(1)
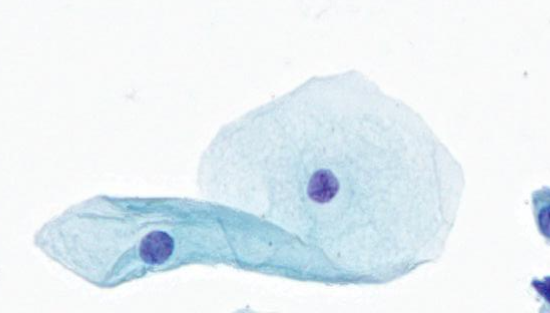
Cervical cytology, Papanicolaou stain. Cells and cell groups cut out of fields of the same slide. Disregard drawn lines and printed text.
{"finding": "intermediate squamous cell(s)", "category": "normal cellular component"}
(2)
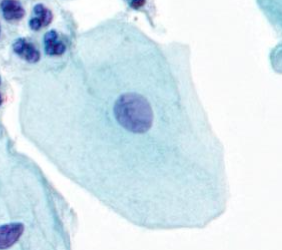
{"finding": "intermediate squamous cell(s)", "category": "normal cellular component"}
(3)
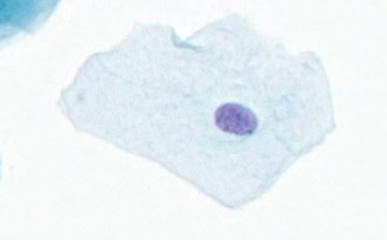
{"finding": "intermediate squamous cell(s)", "category": "normal cellular component"}
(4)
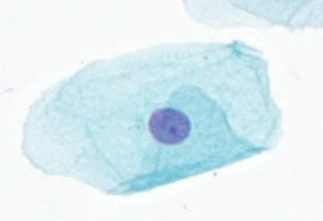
{"finding": "intermediate squamous cell(s)", "category": "normal cellular component"}
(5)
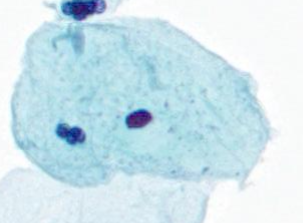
{"finding": "superficial squamous cell(s)", "category": "normal cellular component"}